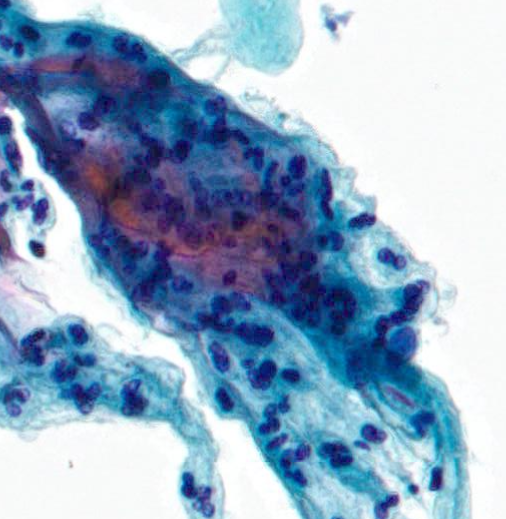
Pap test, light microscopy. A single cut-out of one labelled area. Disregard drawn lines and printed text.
{"finding": "neutrophil(s)"}